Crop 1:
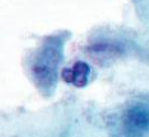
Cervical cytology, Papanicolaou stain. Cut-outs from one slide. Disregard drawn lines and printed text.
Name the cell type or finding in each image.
The finding here is Trichomonas vaginalis.
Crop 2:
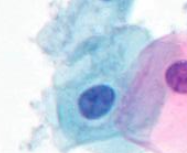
Intermediate squamous cell(s).
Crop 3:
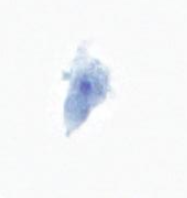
Trichomonas vaginalis.
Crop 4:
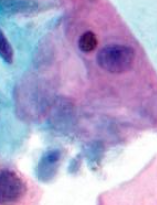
Trichomonas vaginalis.
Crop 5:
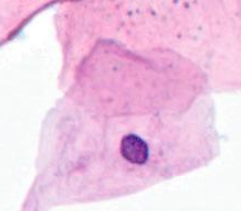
Read as superficial squamous cell(s).
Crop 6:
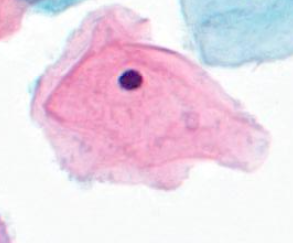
Superficial squamous cell(s). Category: normal cellular component.